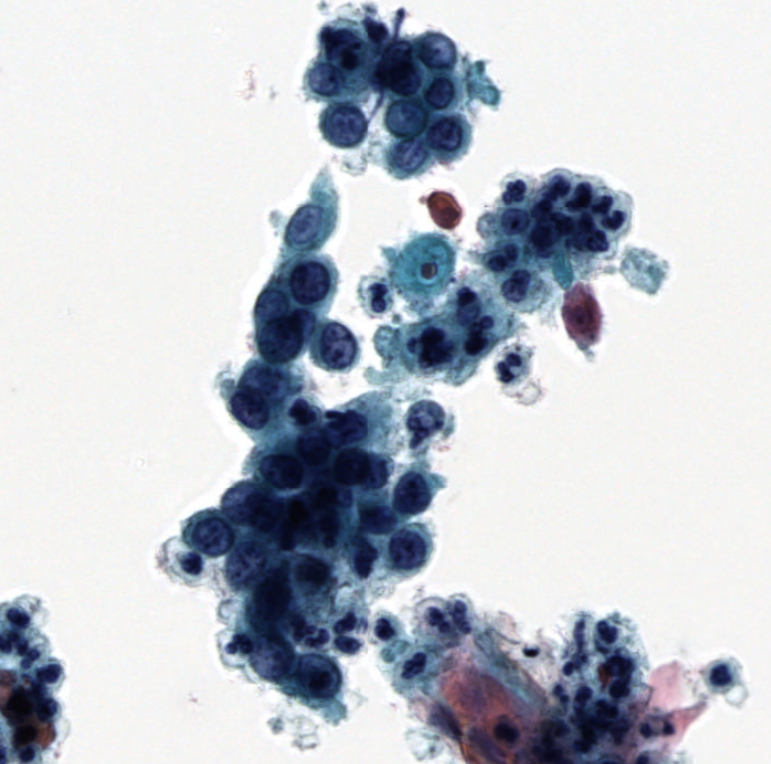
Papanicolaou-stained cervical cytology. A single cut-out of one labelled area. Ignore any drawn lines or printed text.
{"finding": "HSIL", "category": "epithelial cell abnormality, squamous"}